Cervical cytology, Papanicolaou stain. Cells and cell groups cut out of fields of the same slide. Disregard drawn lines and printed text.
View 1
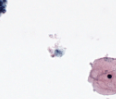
Interpretation: Trichomonas vaginalis.
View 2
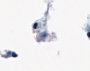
Interpretation: Trichomonas vaginalis.